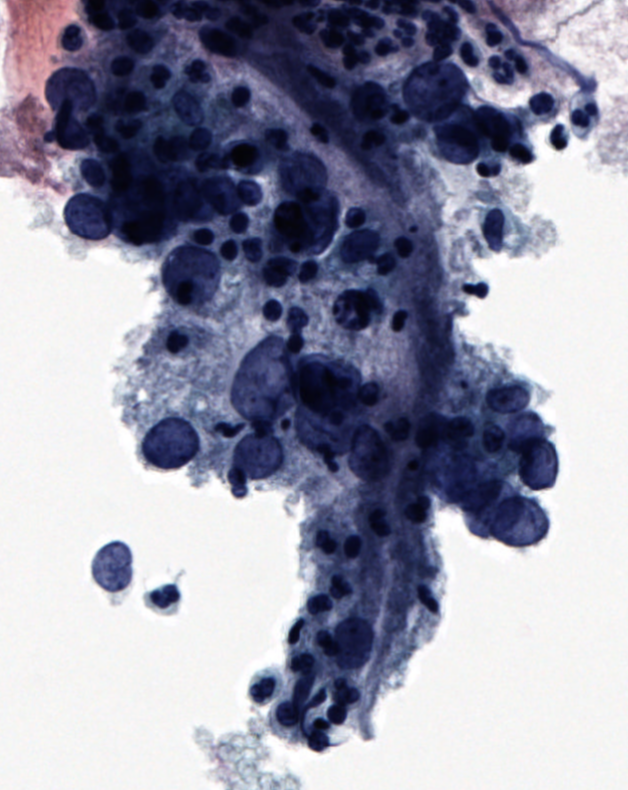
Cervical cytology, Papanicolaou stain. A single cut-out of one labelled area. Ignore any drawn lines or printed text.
This shows high-grade squamous intraepithelial lesion (HSIL).